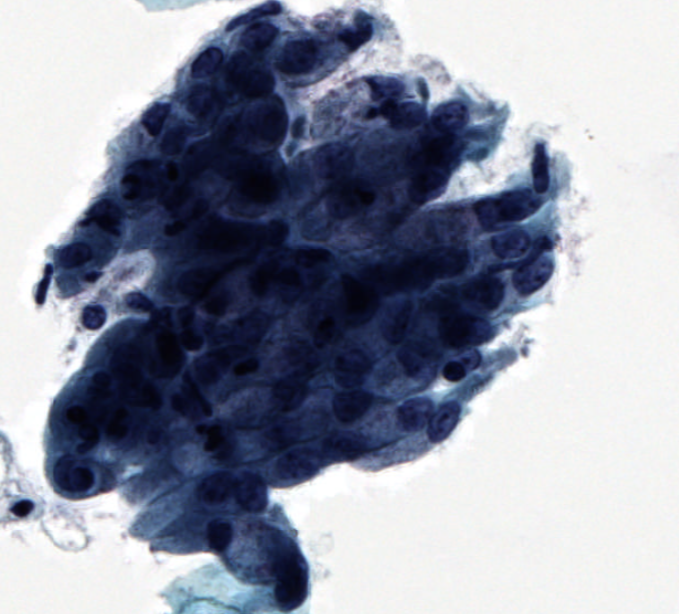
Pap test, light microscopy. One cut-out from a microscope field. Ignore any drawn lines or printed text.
Read as endocervical cell(s).